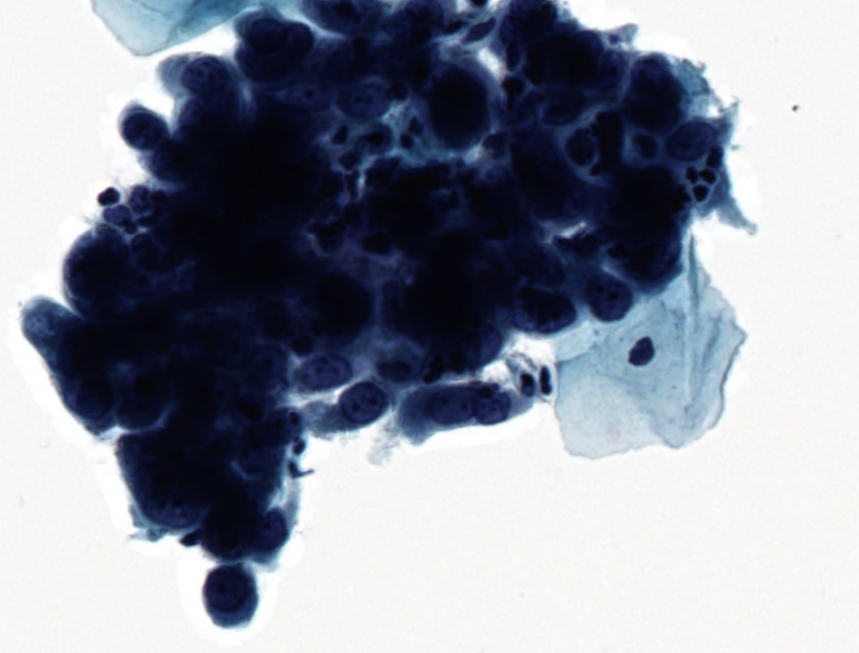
Gynecologic cytology (Pap test).
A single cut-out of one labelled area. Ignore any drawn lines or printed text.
Seen here: adenocarcinoma in situ (AIS) (category: epithelial cell abnormality, glandular).